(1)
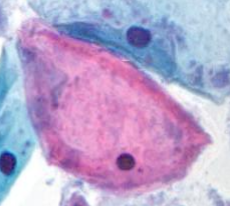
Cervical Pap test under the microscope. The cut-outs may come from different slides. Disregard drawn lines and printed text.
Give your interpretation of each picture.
Seen here: superficial squamous cell(s) (category: normal cellular component).
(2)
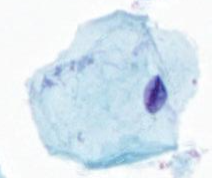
Intermediate squamous cell(s). Category: normal cellular component.
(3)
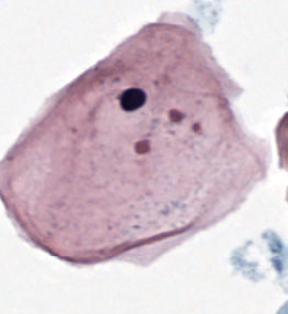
Read as superficial squamous cell(s).
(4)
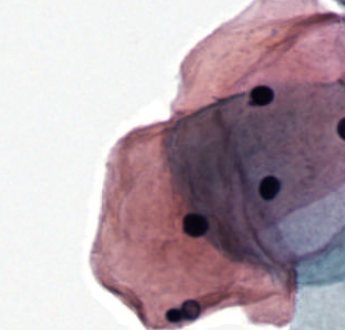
This shows superficial squamous cell(s).
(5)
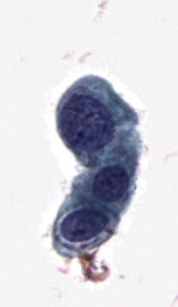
This shows atypical glandular cells, NOS.